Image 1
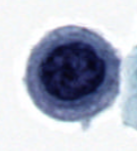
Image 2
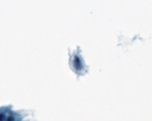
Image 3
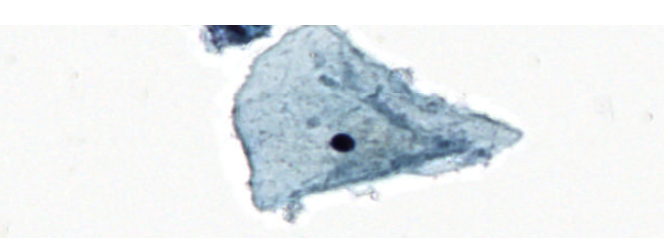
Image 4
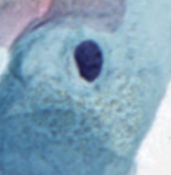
Cervical cytology, Papanicolaou stain.
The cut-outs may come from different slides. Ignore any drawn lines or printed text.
{"image_1": "ASC-H", "image_2": "Trichomonas vaginalis", "image_3": "superficial squamous cell(s)", "image_4": "intermediate squamous cell(s)"}